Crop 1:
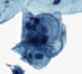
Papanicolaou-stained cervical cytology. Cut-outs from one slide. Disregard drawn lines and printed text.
Finding: pregnancy-associated change
Category: non-neoplastic finding
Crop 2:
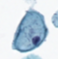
Finding: pregnancy-associated change
Category: non-neoplastic finding
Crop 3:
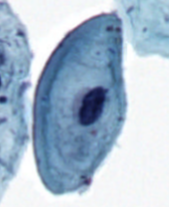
Finding: parabasal cell(s)
Category: normal cellular component
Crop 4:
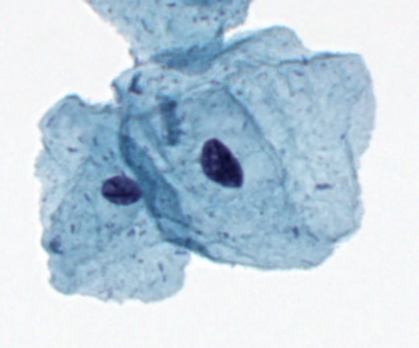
Finding: intermediate squamous cell(s)
Category: normal cellular component